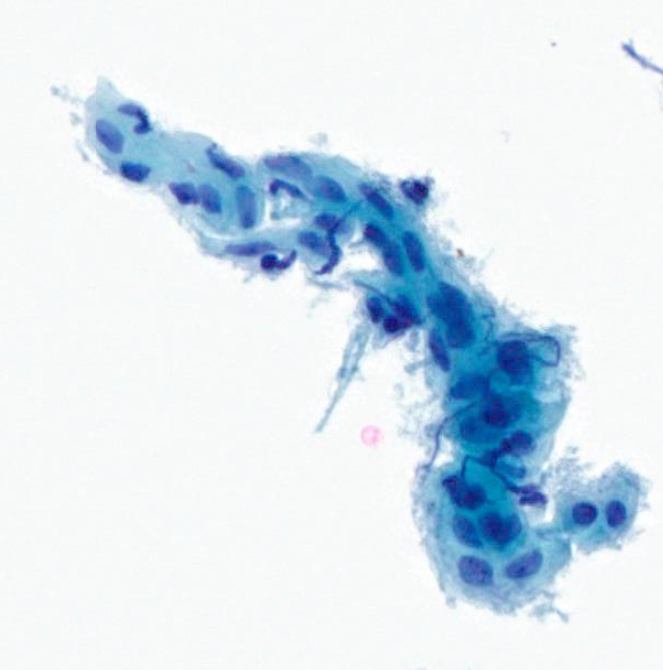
Pap test, light microscopy.
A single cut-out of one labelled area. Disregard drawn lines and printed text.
Read as parabasal cell(s).